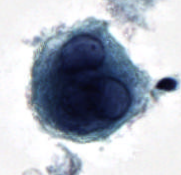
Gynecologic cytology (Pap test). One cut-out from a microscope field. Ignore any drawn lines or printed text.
Finding: HSV-infected cell(s)
Category: organism